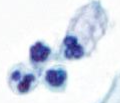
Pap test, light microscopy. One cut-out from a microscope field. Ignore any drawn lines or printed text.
Read as polymorphonuclear neutrophil(s).